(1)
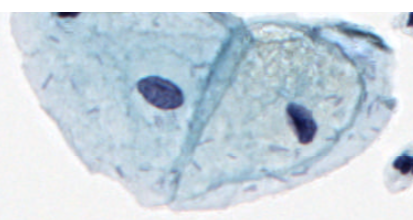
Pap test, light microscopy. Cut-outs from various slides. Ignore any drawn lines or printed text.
Intermediate squamous cell(s).
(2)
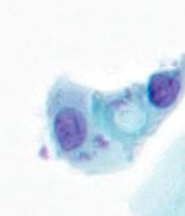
This shows atypical squamous cells, cannot exclude HSIL (ASC-H).
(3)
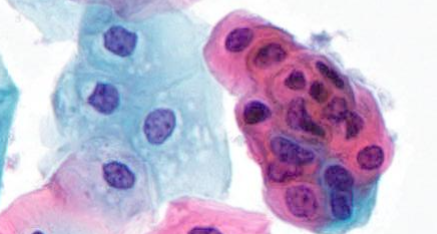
This shows LSIL.
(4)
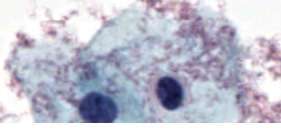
Intermediate squamous cell(s). Category: normal cellular component.
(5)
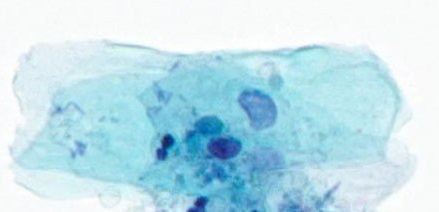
Intermediate squamous cell(s).